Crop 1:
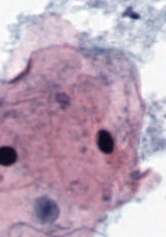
Gynecologic cytology (Pap test).
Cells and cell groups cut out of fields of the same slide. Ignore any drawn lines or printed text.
This shows superficial squamous cell(s).
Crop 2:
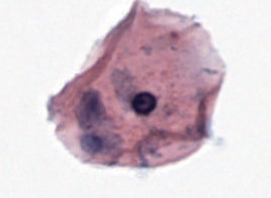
Interpretation: superficial squamous cell(s).
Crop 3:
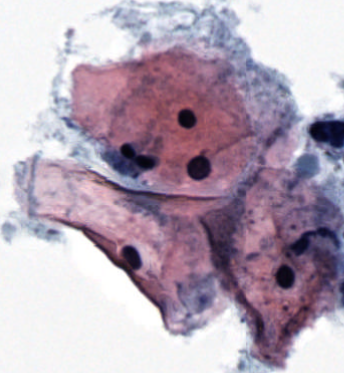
The finding here is superficial squamous cell(s).
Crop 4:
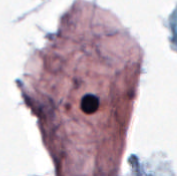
Superficial squamous cell(s). Category: normal cellular component.